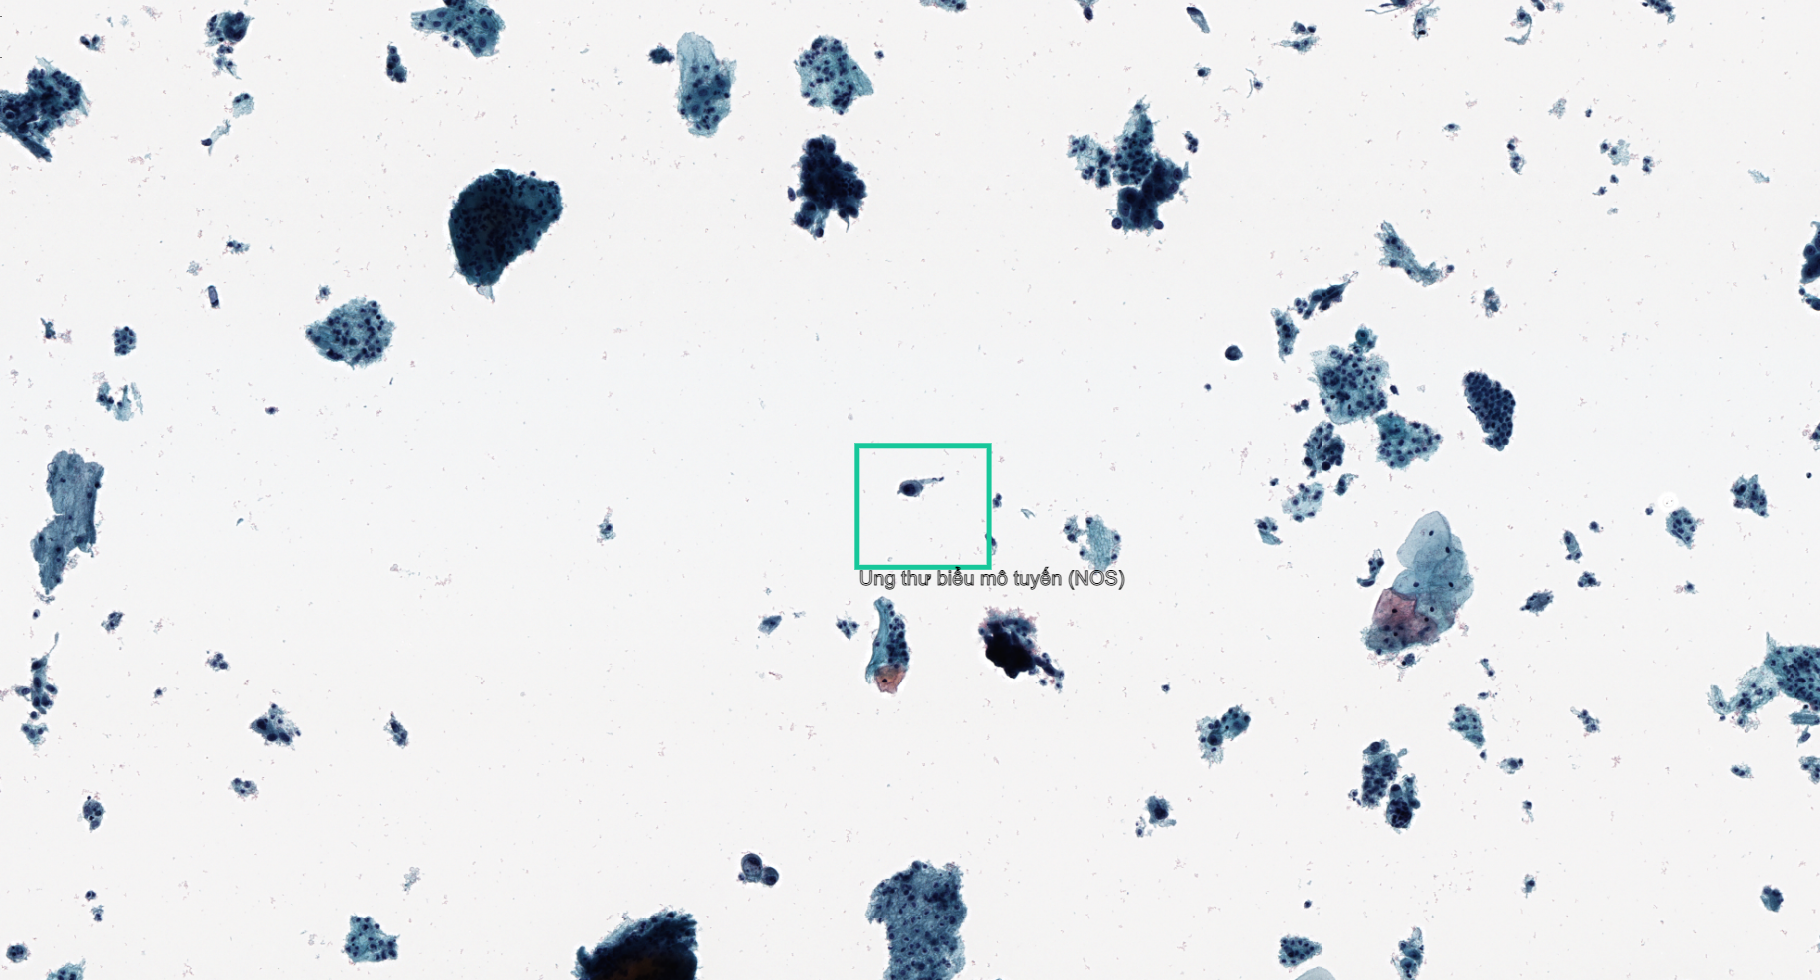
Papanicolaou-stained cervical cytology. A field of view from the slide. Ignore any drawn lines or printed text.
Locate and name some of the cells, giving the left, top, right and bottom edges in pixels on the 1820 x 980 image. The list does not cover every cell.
- left=752, top=115, right=901, bottom=264: high-grade squamous intraepithelial lesion (HSIL)
- left=857, top=446, right=989, bottom=567: ASC-H
- left=878, top=464, right=989, bottom=527: high-grade squamous intraepithelial lesion (HSIL)
- left=1040, top=97, right=1224, bottom=270: high-grade squamous intraepithelial lesion (HSIL)
- left=1106, top=148, right=1223, bottom=239: high-grade squamous intraepithelial lesion (HSIL)
- left=1452, top=362, right=1542, bottom=467: endocervical glandular cell(s)